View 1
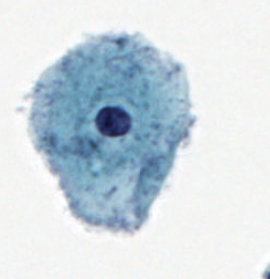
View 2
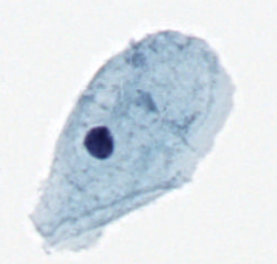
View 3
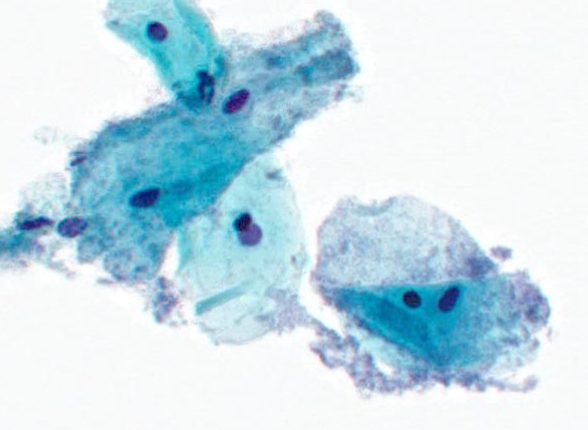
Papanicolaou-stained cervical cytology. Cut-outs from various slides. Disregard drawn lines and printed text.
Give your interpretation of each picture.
View 1: shift in flora suggestive of bacterial vaginosis
View 2: superficial squamous cell(s)
View 3: superficial squamous cell(s)